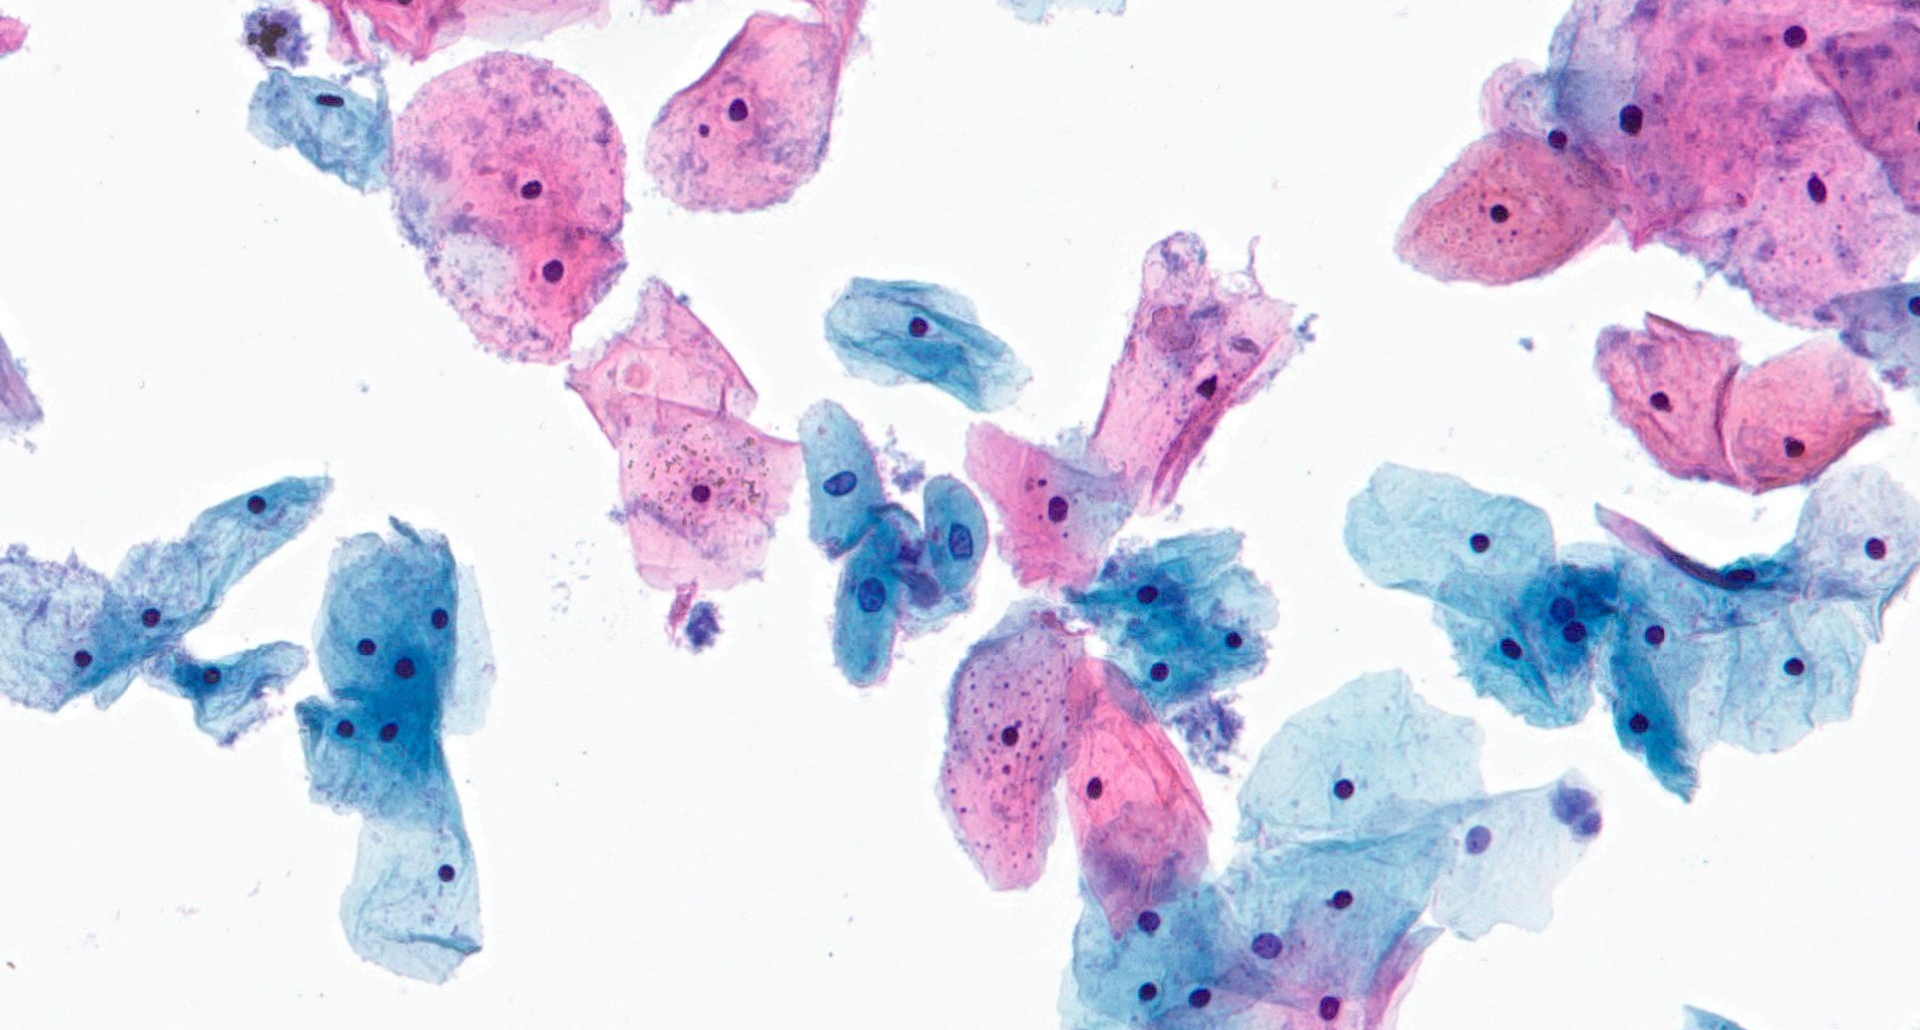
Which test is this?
Papanicolaou-stained cervical cytology.
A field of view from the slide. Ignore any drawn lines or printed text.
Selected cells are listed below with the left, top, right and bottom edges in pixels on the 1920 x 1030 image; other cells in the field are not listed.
Shift in flora suggestive of bacterial vaginosis at left=359, top=40, right=649, bottom=397
Squamous metaplasia at left=777, top=384, right=992, bottom=715
Superficial squamous cell(s) at left=802, top=253, right=1053, bottom=433
Shift in flora suggestive of bacterial vaginosis at left=917, top=590, right=1094, bottom=900
Superficial squamous cell(s) at left=1577, top=300, right=1909, bottom=501